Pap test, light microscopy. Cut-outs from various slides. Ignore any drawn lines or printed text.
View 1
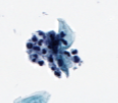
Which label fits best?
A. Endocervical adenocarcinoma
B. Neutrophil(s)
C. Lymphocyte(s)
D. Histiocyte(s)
B. Neutrophil(s)
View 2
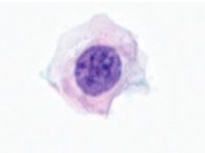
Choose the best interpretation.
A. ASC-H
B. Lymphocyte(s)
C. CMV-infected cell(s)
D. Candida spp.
A. ASC-H
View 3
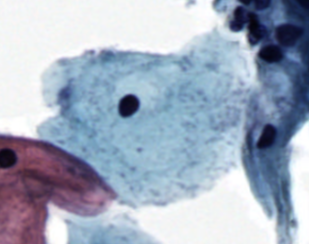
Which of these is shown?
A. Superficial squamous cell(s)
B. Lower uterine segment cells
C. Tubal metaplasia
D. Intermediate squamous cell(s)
A. Superficial squamous cell(s)